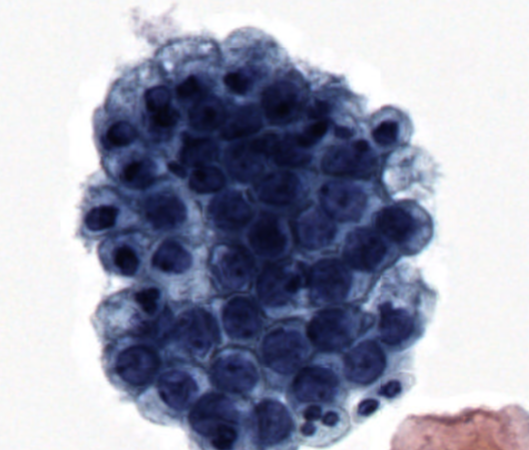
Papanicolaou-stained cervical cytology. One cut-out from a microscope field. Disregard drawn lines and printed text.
{"finding": "endocervical cell(s)", "category": "normal cellular component"}